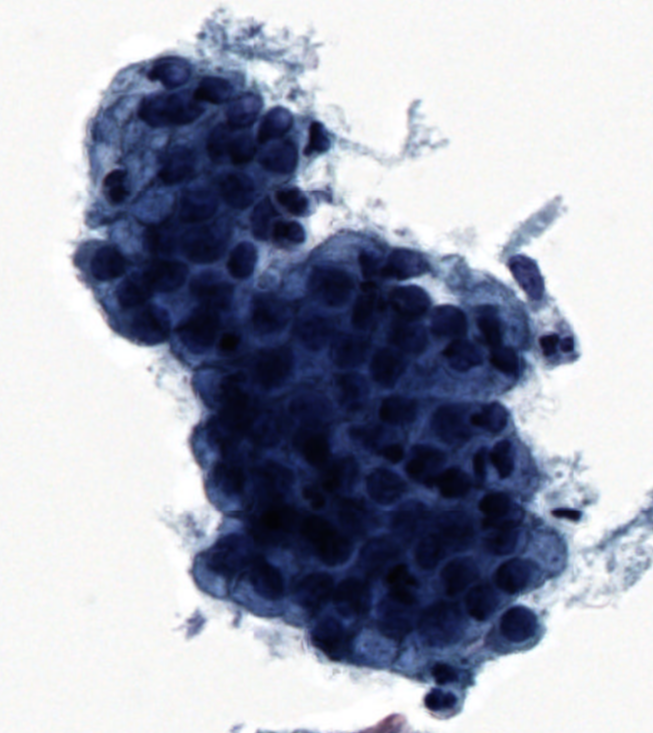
Pap test, light microscopy.
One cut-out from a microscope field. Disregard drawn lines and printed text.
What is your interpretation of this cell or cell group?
Interpretation: endocervical cell(s).